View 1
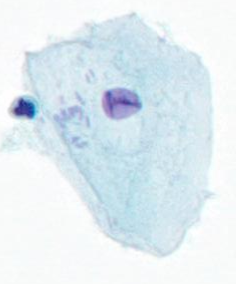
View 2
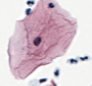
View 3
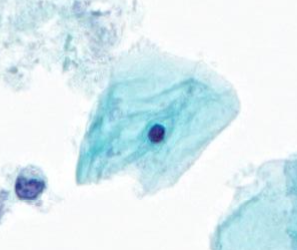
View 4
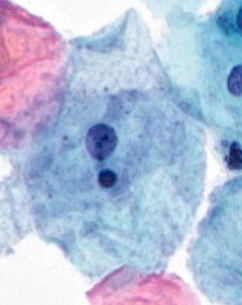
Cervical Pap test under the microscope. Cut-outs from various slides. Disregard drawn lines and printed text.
View 1: intermediate squamous cell(s)
View 2: superficial squamous cell(s)
View 3: superficial squamous cell(s)
View 4: Gardnerella vaginalis (shift in flora suggestive of bacterial vaginosis)